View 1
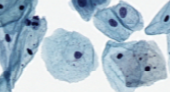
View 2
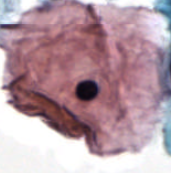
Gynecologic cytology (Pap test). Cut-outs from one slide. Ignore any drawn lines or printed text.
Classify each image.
View 1: intermediate squamous cell(s)
View 2: superficial squamous cell(s)